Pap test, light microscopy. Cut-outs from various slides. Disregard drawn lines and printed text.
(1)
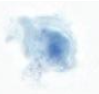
Trichomonas vaginalis. Category: organism.
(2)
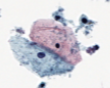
Interpretation: superficial squamous cell(s).
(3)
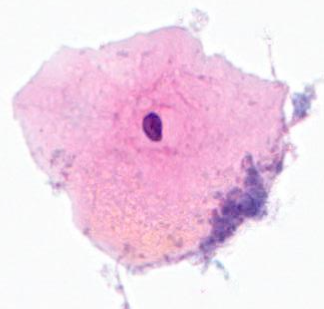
Superficial squamous cell(s).
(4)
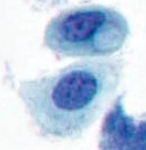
High-grade squamous intraepithelial lesion (HSIL).